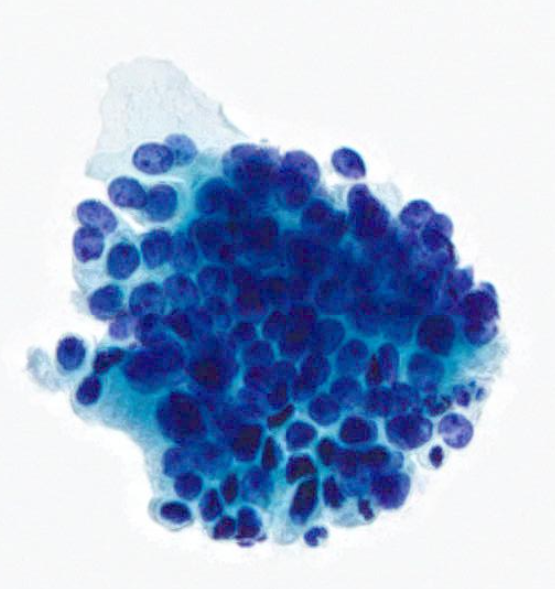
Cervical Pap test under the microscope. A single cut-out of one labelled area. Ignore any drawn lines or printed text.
Finding: atypical endocervical cells, not otherwise specified
Category: epithelial cell abnormality, glandular